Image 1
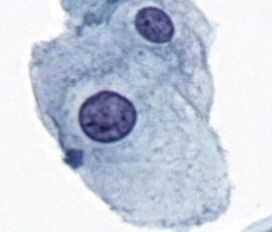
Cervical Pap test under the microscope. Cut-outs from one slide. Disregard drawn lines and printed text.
This shows ASC-US.
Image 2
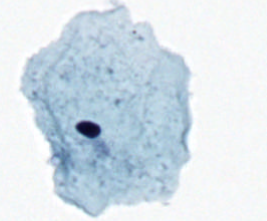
Read as superficial squamous cell(s).
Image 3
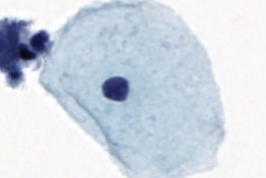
Superficial squamous cell(s). Category: normal cellular component.